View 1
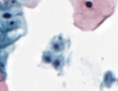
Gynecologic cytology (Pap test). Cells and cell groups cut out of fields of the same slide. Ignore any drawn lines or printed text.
Interpretation: Trichomonas vaginalis.
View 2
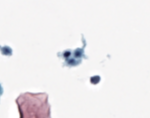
Seen here: Trichomonas vaginalis (category: organism).
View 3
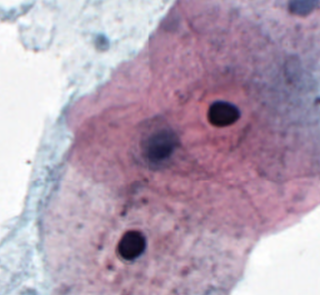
Read as Trichomonas vaginalis.